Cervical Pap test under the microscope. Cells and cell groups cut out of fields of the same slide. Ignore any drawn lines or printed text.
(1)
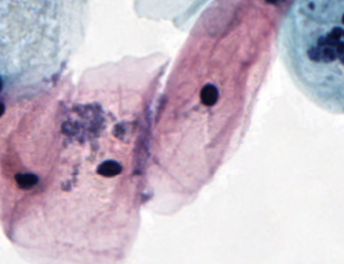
Seen here: superficial squamous cell(s) (category: normal cellular component).
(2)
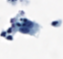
Endocervical cell(s).
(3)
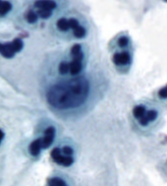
Interpretation: squamous metaplasia.
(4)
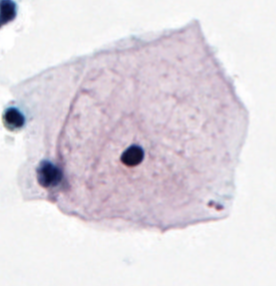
Interpretation: superficial squamous cell(s).
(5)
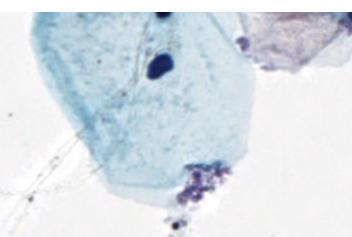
This shows superficial squamous cell(s).
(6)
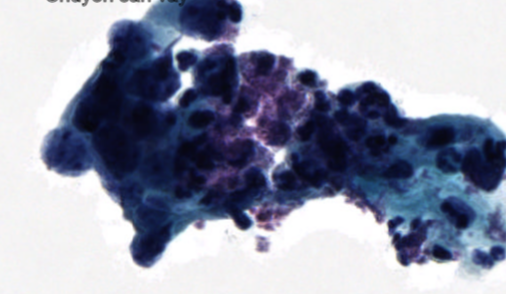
Squamous metaplasia.